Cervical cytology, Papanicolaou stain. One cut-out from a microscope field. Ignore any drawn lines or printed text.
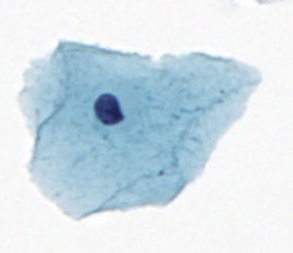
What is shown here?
Interpretation: intermediate squamous cell(s).